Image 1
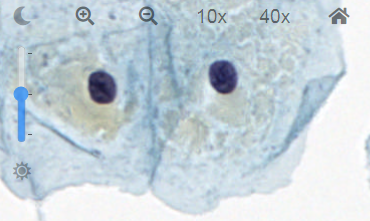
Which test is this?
Cervical cytology, Papanicolaou stain.
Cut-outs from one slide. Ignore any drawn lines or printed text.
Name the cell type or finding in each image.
The finding here is intermediate squamous cell(s).
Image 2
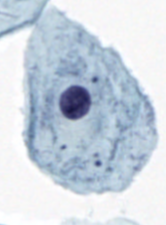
Intermediate squamous cell(s).
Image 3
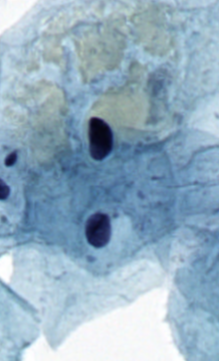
Intermediate squamous cell(s).
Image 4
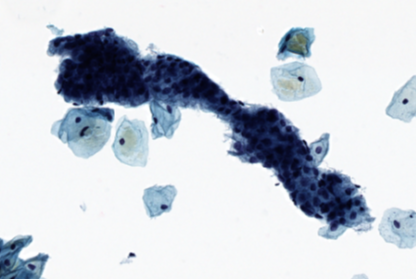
This shows endocervical glandular cell(s).
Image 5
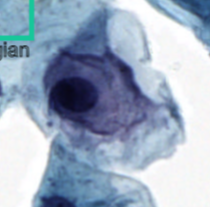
Interpretation: LSIL.
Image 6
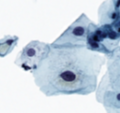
Read as intermediate squamous cell(s).
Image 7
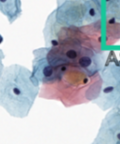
Read as ASC-US.
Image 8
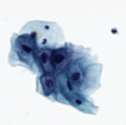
Interpretation: LSIL.